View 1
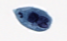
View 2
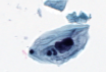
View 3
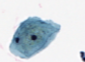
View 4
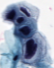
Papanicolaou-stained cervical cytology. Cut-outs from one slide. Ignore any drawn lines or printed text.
View 1: high-grade squamous intraepithelial lesion (HSIL)
View 2: atypical squamous cells, cannot exclude HSIL (ASC-H)
View 3: pregnancy-associated change
View 4: high-grade squamous intraepithelial lesion (HSIL)